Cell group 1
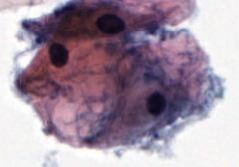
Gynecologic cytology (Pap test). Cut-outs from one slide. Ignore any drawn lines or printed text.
Read as superficial squamous cell(s).
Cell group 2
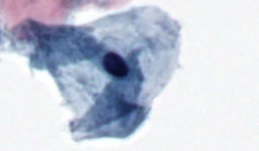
The finding here is intermediate squamous cell(s).
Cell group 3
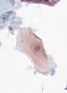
Read as keratotic change.
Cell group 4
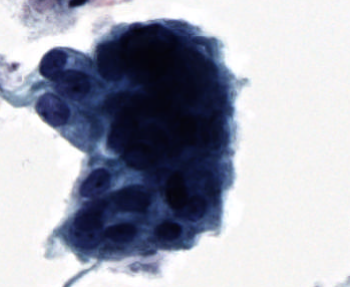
Seen here: endocervical cell(s) (category: normal cellular component).